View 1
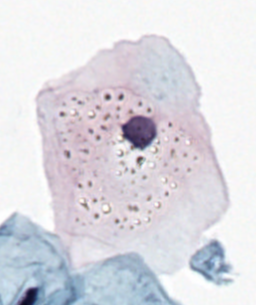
Cervical Pap test under the microscope.
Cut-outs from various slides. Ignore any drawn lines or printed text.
Superficial squamous cell(s).
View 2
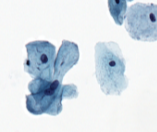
Interpretation: intermediate squamous cell(s).
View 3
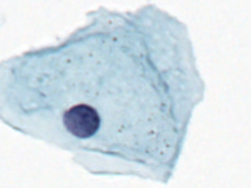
Intermediate squamous cell(s).
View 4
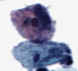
This shows Gardnerella vaginalis.
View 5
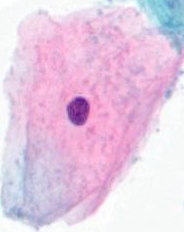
This shows superficial squamous cell(s).
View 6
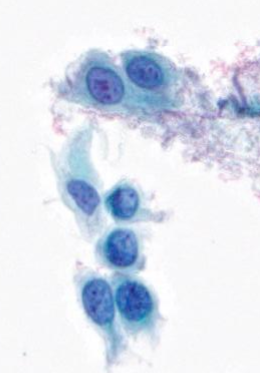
Seen here: HSIL (category: epithelial cell abnormality, squamous).
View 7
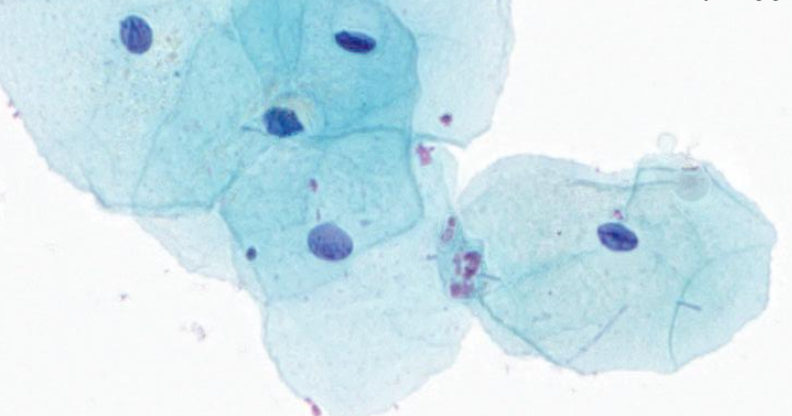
Read as intermediate squamous cell(s).
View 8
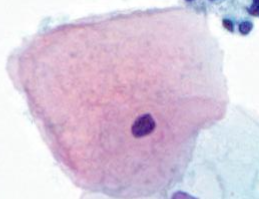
Superficial squamous cell(s). Category: normal cellular component.